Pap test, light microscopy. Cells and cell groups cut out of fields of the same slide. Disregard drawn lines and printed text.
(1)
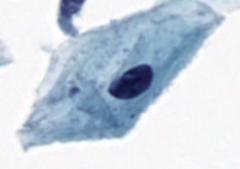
Read as intermediate squamous cell(s).
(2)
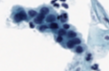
Read as endocervical cell(s).